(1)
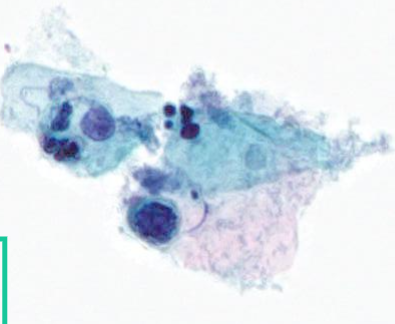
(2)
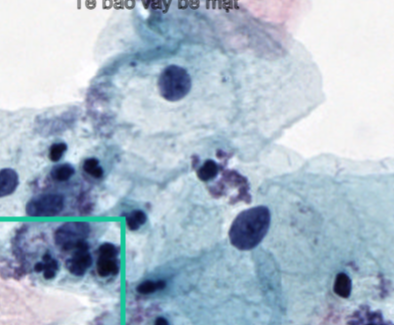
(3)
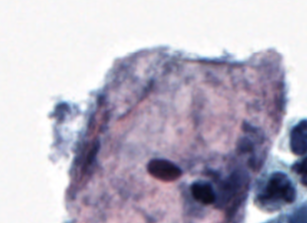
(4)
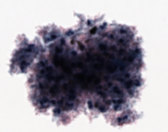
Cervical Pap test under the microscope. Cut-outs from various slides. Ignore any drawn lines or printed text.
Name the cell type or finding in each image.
Image 1: atypical squamous cells of undetermined significance (ASC-US)
Image 2: intermediate squamous cell(s)
Image 3: shift in flora suggestive of bacterial vaginosis
Image 4: polymorphonuclear neutrophil(s)